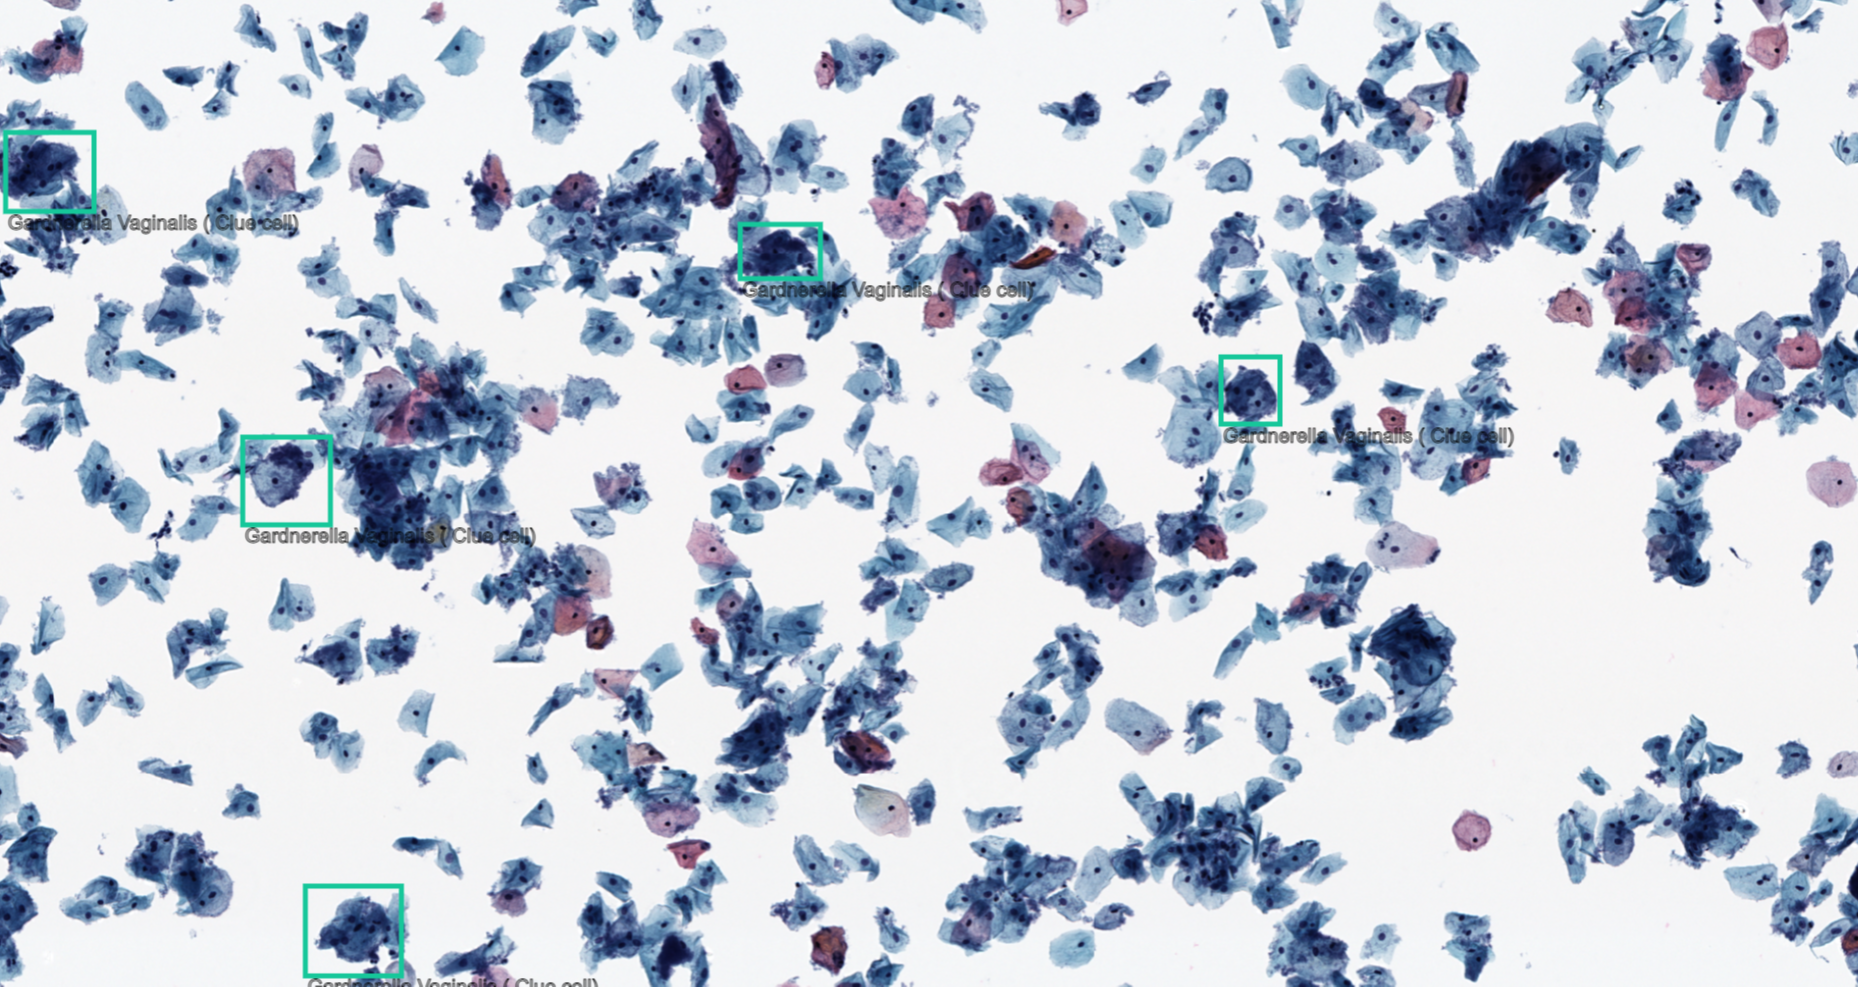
Gynecologic cytology (Pap test).
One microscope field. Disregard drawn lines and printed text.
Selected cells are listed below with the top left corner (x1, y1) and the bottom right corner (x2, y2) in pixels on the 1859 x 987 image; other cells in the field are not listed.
Shift in flora suggestive of bacterial vaginosis at x1=6, y1=133, x2=95, y2=212
Shift in flora suggestive of bacterial vaginosis at x1=243, y1=438, x2=331, y2=525
Shift in flora suggestive of bacterial vaginosis at x1=306, y1=887, x2=402, y2=976
Shift in flora suggestive of bacterial vaginosis at x1=741, y1=225, x2=821, y2=279
Shift in flora suggestive of bacterial vaginosis at x1=1155, y1=508, x2=1212, y2=557
Shift in flora suggestive of bacterial vaginosis at x1=1222, y1=357, x2=1280, y2=425
Shift in flora suggestive of bacterial vaginosis at x1=1292, y1=337, x2=1352, y2=410